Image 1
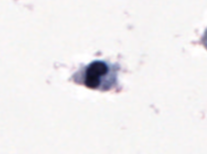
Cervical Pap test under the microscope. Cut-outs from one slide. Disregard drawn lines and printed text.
Read as histiocyte(s).
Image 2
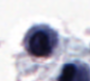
Interpretation: histiocyte(s).
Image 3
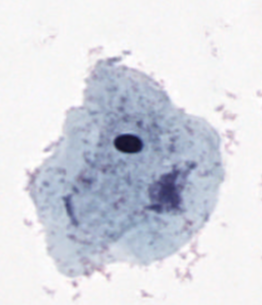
Read as superficial squamous cell(s).
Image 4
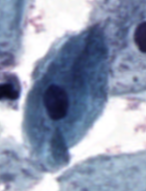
Interpretation: squamous metaplasia.
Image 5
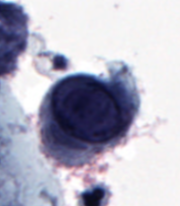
Interpretation: squamous metaplasia.
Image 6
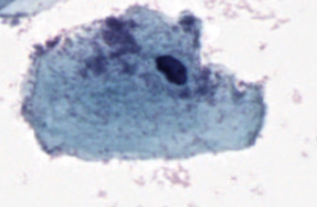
Read as superficial squamous cell(s).